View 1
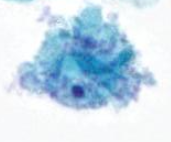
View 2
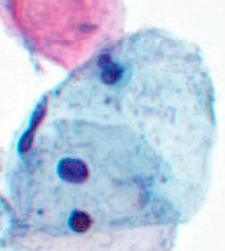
Pap test, light microscopy.
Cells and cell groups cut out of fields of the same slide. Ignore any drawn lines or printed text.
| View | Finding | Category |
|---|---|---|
| 1 | Gardnerella vaginalis (shift in flora suggestive of bacterial vaginosis) | organism |
| 2 | superficial squamous cell(s) | normal cellular component |